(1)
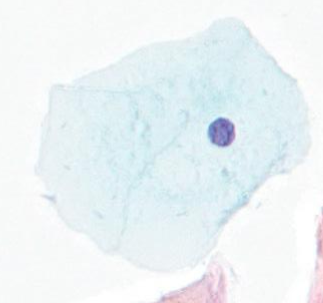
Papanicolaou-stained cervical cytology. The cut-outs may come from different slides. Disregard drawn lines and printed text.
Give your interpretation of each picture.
Interpretation: intermediate squamous cell(s).
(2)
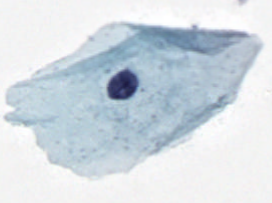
This shows intermediate squamous cell(s).
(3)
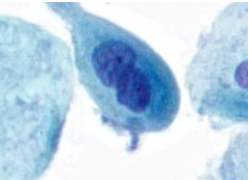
ASC-H. Category: epithelial cell abnormality, squamous.
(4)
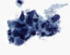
HSIL. Category: epithelial cell abnormality, squamous.
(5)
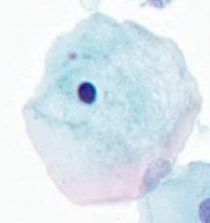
Seen here: superficial squamous cell(s) (category: normal cellular component).
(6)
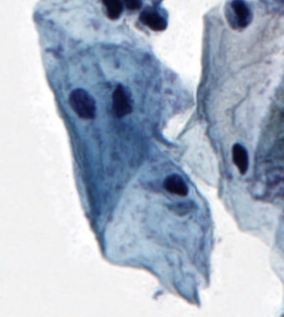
Seen here: intermediate squamous cell(s) (category: normal cellular component).
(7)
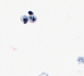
Interpretation: neutrophil(s).
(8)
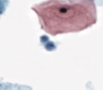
Trichomonas vaginalis. Category: organism.